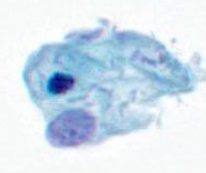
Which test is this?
Papanicolaou-stained cervical cytology.
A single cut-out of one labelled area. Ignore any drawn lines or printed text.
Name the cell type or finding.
Read as intermediate squamous cell(s).